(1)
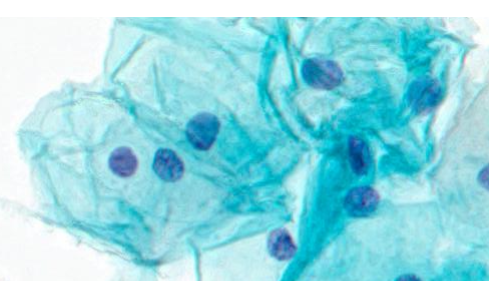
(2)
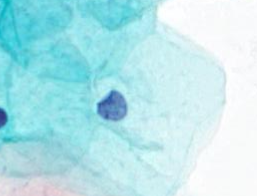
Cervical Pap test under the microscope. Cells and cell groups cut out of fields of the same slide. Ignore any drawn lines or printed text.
Image 1: intermediate squamous cell(s)
Image 2: intermediate squamous cell(s)